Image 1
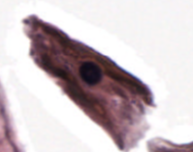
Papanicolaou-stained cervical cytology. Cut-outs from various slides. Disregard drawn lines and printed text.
This shows superficial squamous cell(s).
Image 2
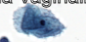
Seen here: Gardnerella vaginalis (category: organism).
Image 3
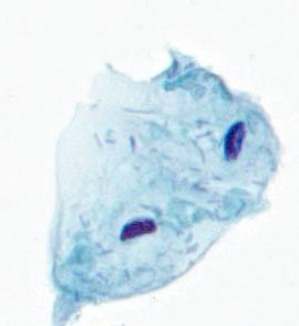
Seen here: superficial squamous cell(s) (category: normal cellular component).